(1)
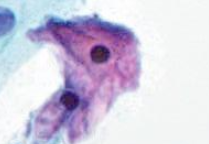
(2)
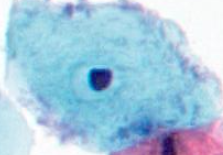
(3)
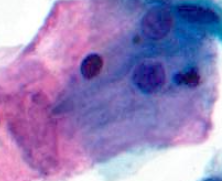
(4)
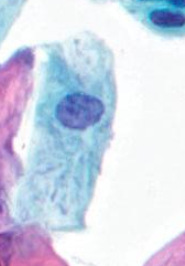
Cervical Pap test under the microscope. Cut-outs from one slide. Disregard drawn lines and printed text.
Image 1: superficial squamous cell(s)
Image 2: superficial squamous cell(s)
Image 3: superficial squamous cell(s)
Image 4: squamous cell(s) with repair